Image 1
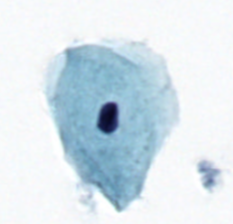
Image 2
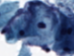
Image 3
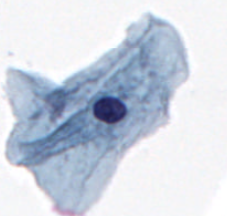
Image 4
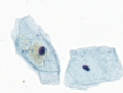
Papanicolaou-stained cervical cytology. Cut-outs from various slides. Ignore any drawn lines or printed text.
Image 1: intermediate squamous cell(s)
Image 2: shift in flora suggestive of bacterial vaginosis
Image 3: intermediate squamous cell(s)
Image 4: intermediate squamous cell(s)